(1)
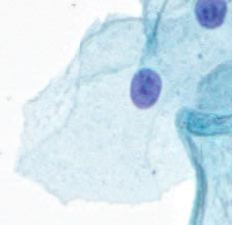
Pap test, light microscopy.
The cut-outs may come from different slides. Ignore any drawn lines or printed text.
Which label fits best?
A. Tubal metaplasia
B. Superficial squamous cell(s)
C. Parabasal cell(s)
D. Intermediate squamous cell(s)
D. Intermediate squamous cell(s)
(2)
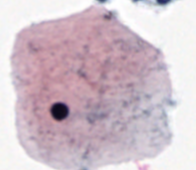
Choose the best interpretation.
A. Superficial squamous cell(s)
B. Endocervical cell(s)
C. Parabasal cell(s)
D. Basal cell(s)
A. Superficial squamous cell(s)